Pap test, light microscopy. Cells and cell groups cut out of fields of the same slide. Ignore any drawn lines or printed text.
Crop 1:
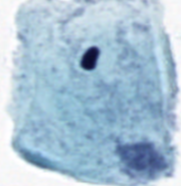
Finding: superficial squamous cell(s)
Category: normal cellular component
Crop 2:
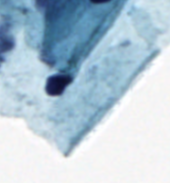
Finding: superficial squamous cell(s)
Category: normal cellular component
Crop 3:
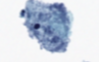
Finding: shift in flora suggestive of bacterial vaginosis
Category: organism
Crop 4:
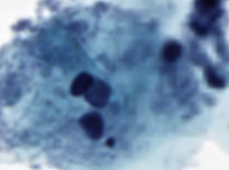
Finding: shift in flora suggestive of bacterial vaginosis
Category: organism
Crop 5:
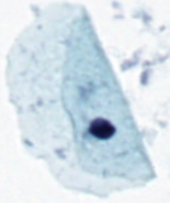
Finding: superficial squamous cell(s)
Category: normal cellular component
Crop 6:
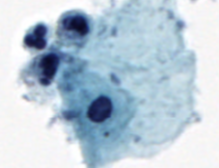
Finding: superficial squamous cell(s)
Category: normal cellular component
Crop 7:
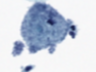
Finding: shift in flora suggestive of bacterial vaginosis
Category: organism
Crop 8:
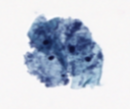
Finding: shift in flora suggestive of bacterial vaginosis
Category: organism